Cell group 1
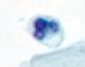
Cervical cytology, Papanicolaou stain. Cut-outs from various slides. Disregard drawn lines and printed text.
Finding: polymorphonuclear neutrophil(s)
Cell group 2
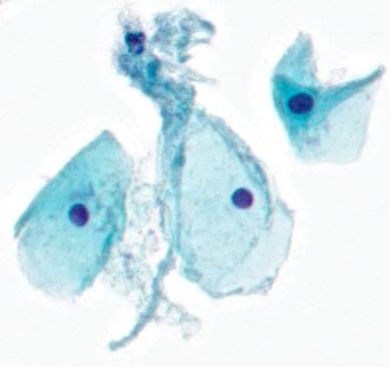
Finding: intermediate squamous cell(s)
Category: normal cellular component